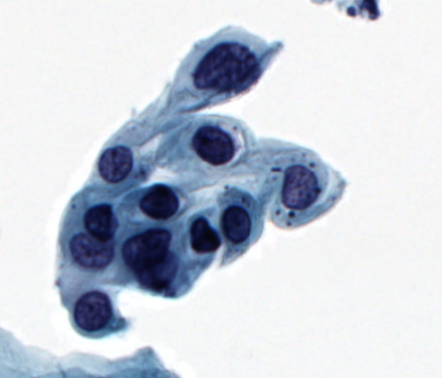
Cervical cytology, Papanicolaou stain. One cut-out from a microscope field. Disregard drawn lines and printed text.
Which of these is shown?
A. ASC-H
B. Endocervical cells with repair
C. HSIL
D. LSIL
A. ASC-H